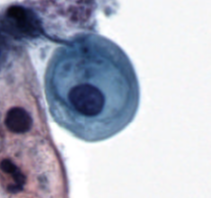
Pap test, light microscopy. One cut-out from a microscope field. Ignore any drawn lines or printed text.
ASC-US. Category: epithelial cell abnormality, squamous.